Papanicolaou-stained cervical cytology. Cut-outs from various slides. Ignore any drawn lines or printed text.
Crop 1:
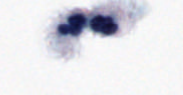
Read as polymorphonuclear neutrophil(s).
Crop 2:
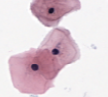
The finding here is superficial squamous cell(s).
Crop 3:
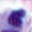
Interpretation: polymorphonuclear neutrophil(s).
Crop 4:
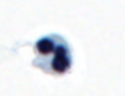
Interpretation: polymorphonuclear neutrophil(s).
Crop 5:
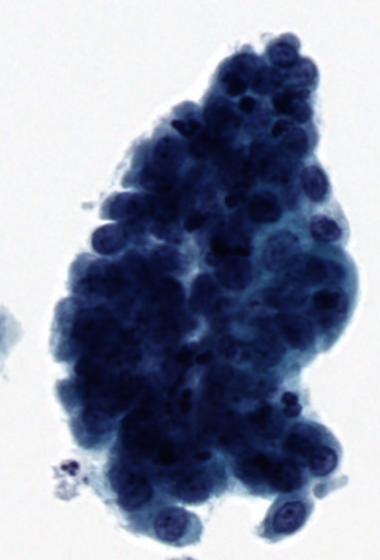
This shows endometrial cells.
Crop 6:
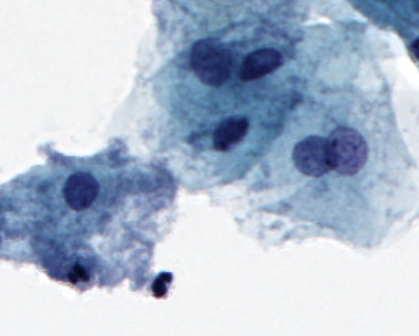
Gardnerella vaginalis.